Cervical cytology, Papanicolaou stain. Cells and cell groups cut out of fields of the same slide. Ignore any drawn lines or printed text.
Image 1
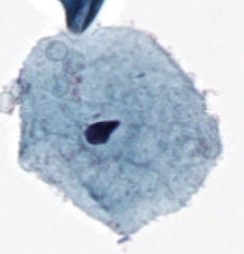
{"finding": "intermediate squamous cell(s)", "category": "normal cellular component"}
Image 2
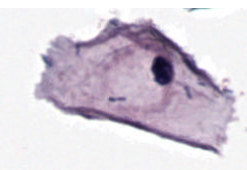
{"finding": "superficial squamous cell(s)", "category": "normal cellular component"}